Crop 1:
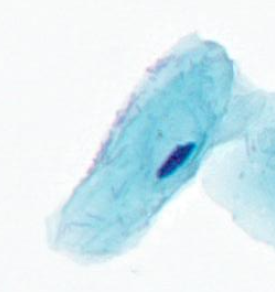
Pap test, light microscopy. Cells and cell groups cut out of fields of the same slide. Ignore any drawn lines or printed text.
Finding: superficial squamous cell(s)
Category: normal cellular component
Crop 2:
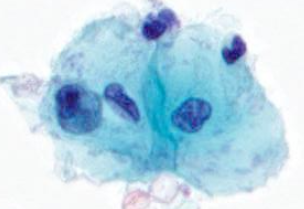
Finding: intermediate squamous cell(s)
Category: normal cellular component
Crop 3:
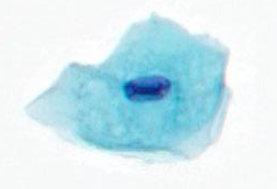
Finding: intermediate squamous cell(s)
Category: normal cellular component
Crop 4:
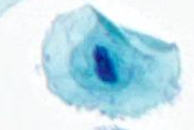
Finding: intermediate squamous cell(s)
Category: normal cellular component
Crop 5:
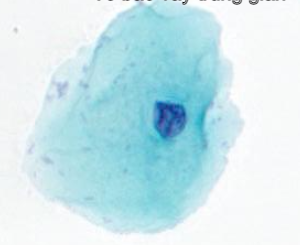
Finding: intermediate squamous cell(s)
Category: normal cellular component